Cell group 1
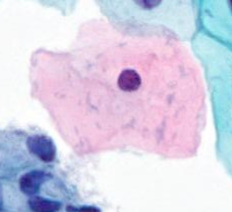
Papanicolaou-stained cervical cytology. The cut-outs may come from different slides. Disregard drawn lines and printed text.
{"finding": "superficial squamous cell(s)", "category": "normal cellular component"}
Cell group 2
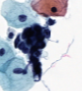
{"finding": "ASC-H", "category": "epithelial cell abnormality, squamous"}